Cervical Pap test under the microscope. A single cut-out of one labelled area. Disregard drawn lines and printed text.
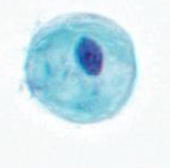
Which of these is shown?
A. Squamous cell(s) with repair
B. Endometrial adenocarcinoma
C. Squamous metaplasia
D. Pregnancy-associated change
C. Squamous metaplasia